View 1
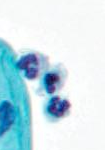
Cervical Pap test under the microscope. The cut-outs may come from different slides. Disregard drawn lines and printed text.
{"finding": "neutrophil(s)"}
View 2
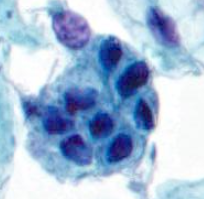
{"finding": "parabasal cell(s)", "category": "normal cellular component"}
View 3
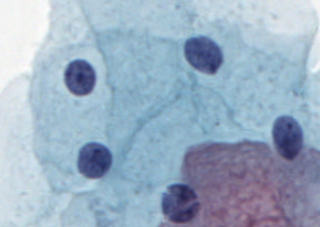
{"finding": "intermediate squamous cell(s)", "category": "normal cellular component"}
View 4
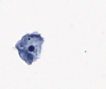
{"finding": "Gardnerella vaginalis", "category": "organism"}